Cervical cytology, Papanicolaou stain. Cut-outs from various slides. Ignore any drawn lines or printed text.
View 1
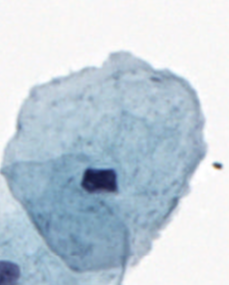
Read as superficial squamous cell(s).
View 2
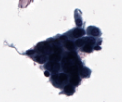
Read as atypical endocervical cells, NOS.